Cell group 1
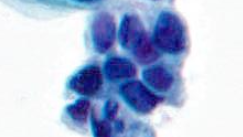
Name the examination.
Cervical cytology, Papanicolaou stain.
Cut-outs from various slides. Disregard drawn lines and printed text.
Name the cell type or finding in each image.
Seen here: HSIL (category: epithelial cell abnormality, squamous).
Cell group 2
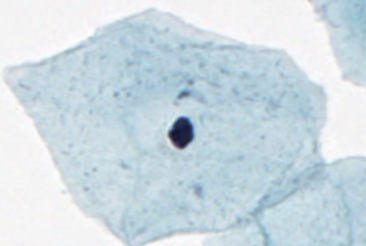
Superficial squamous cell(s).
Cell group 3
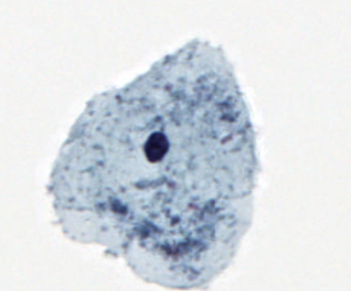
Superficial squamous cell(s). Category: normal cellular component.
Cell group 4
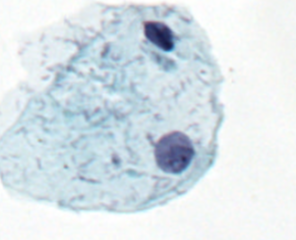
Interpretation: intermediate squamous cell(s).
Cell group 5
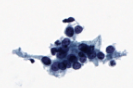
The finding here is HSIL.
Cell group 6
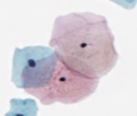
Read as superficial squamous cell(s).